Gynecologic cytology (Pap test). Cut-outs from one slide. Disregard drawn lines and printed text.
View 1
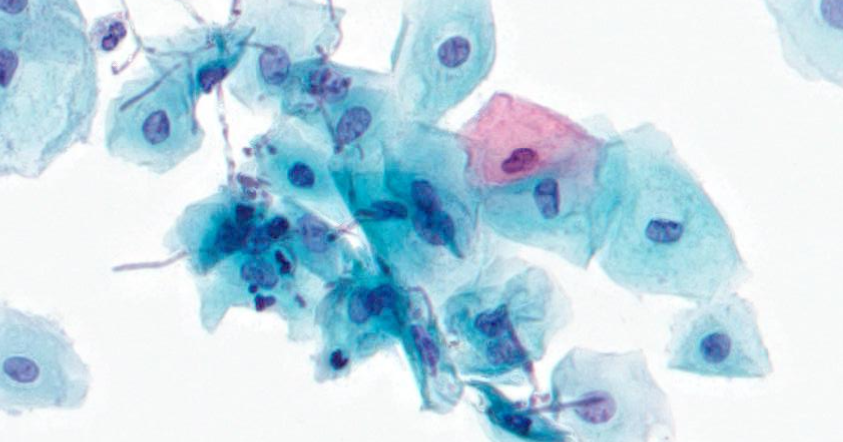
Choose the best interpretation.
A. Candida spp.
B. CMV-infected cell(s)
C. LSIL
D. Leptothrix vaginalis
A. Candida spp.
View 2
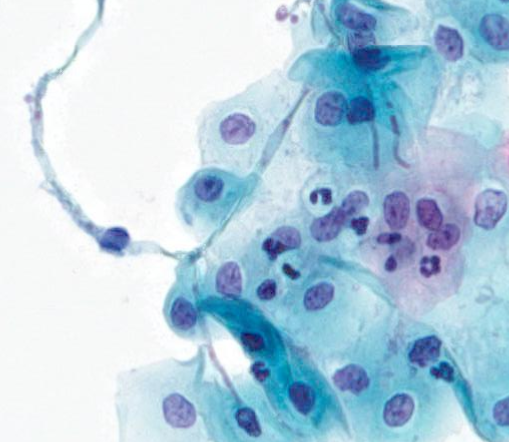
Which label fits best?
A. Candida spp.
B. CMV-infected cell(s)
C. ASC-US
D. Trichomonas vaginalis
A. Candida spp.